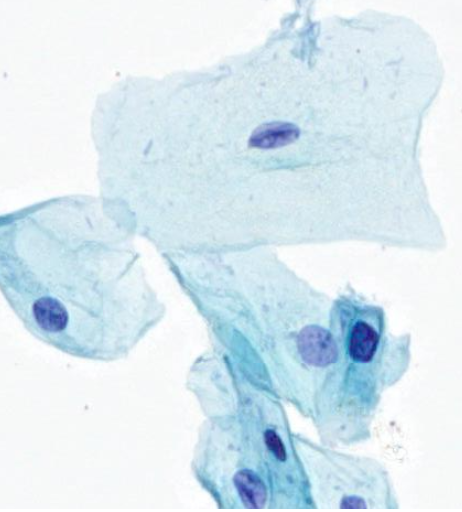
Cervical Pap test under the microscope.
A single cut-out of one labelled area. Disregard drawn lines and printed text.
Finding: intermediate squamous cell(s)
Category: normal cellular component